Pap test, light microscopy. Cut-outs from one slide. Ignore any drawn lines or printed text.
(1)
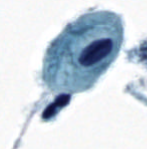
Seen here: intermediate squamous cell(s) (category: normal cellular component).
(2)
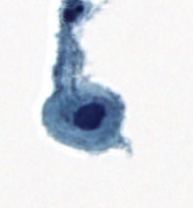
Parabasal cell(s).
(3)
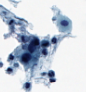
Read as low-grade squamous intraepithelial lesion (LSIL).
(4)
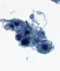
Parabasal cell(s).
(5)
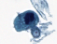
Interpretation: HSIL.